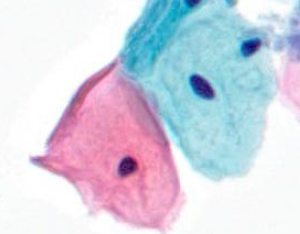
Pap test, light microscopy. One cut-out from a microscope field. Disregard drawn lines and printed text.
Interpretation: superficial squamous cell(s).